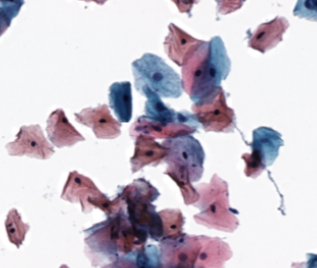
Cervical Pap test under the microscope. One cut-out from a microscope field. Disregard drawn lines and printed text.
Candida spp.